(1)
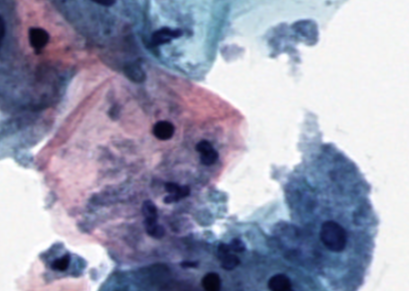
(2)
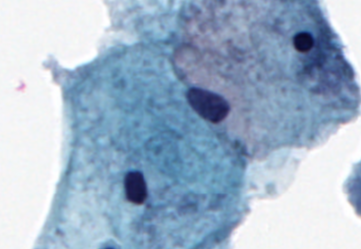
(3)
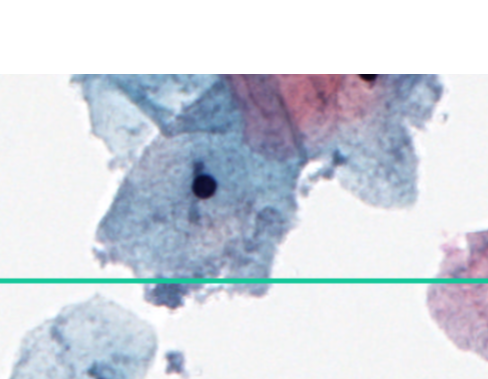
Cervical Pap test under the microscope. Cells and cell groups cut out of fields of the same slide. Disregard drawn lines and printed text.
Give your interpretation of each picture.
Image 1: shift in flora suggestive of bacterial vaginosis
Image 2: shift in flora suggestive of bacterial vaginosis
Image 3: shift in flora suggestive of bacterial vaginosis